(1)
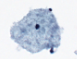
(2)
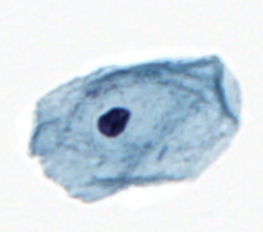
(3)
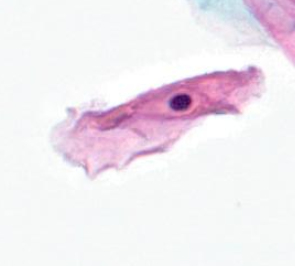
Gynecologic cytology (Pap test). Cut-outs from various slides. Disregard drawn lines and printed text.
Image 1: shift in flora suggestive of bacterial vaginosis
Image 2: intermediate squamous cell(s)
Image 3: superficial squamous cell(s)